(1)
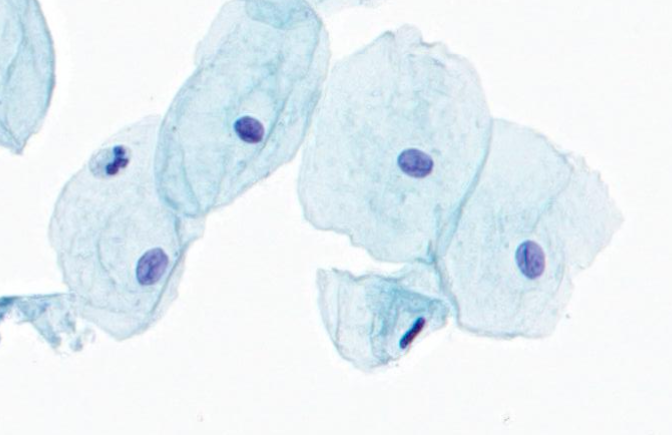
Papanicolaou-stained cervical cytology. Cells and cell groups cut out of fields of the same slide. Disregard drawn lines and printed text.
Finding: intermediate squamous cell(s)
Category: normal cellular component
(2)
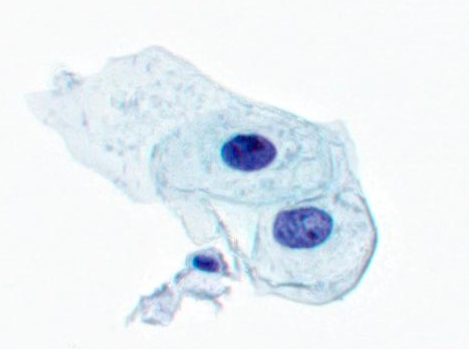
Finding: ASC-US
Category: epithelial cell abnormality, squamous
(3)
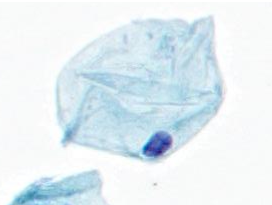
Finding: superficial squamous cell(s)
Category: normal cellular component
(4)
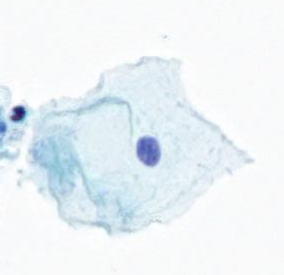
Finding: intermediate squamous cell(s)
Category: normal cellular component
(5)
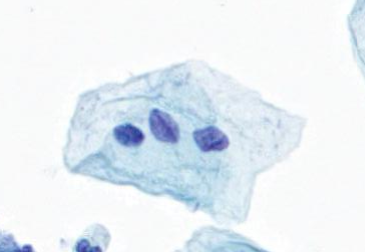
Finding: intermediate squamous cell(s)
Category: normal cellular component
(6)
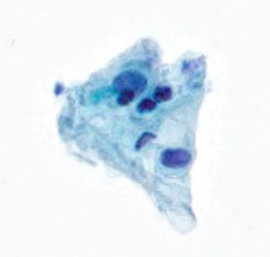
Finding: intermediate squamous cell(s)
Category: normal cellular component
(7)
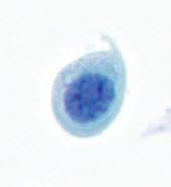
Finding: ASC-H
Category: epithelial cell abnormality, squamous
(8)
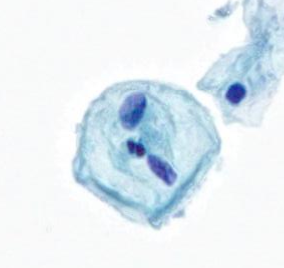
Finding: intermediate squamous cell(s)
Category: normal cellular component